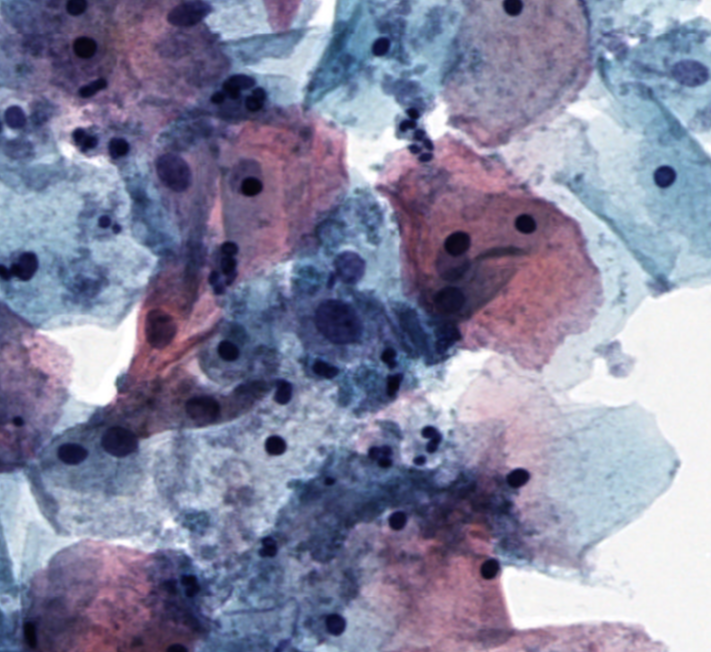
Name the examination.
Papanicolaou-stained cervical cytology.
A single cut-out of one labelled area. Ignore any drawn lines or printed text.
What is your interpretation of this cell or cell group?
The finding here is ASC-US.